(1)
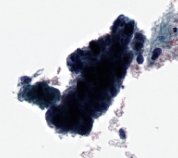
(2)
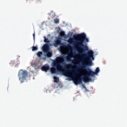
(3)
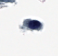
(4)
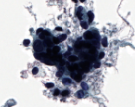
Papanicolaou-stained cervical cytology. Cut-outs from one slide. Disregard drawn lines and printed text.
{"image_1": "HSIL", "image_2": "HSIL", "image_3": "HSIL", "image_4": "HSIL"}